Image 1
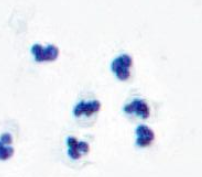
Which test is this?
Gynecologic cytology (Pap test).
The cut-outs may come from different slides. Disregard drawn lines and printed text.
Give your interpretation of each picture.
This shows neutrophil(s).
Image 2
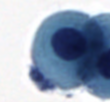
Read as parabasal cell(s).
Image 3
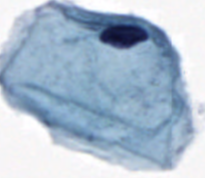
Read as superficial squamous cell(s).